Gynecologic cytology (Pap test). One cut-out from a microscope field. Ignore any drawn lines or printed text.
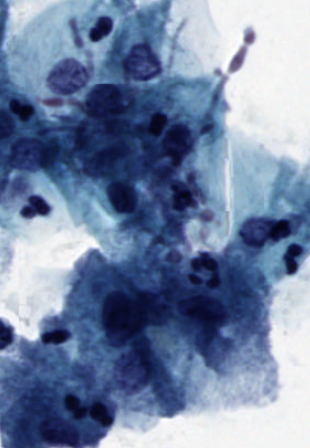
{"finding": "Candida spp.", "category": "organism"}